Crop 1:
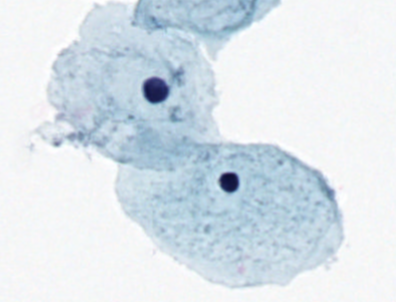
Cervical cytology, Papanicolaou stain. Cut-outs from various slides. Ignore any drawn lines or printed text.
Seen here: superficial squamous cell(s) (category: normal cellular component).
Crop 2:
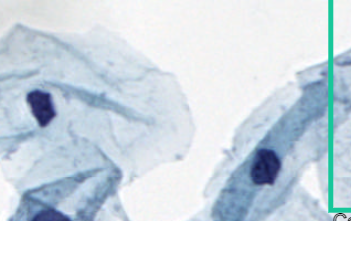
Intermediate squamous cell(s).
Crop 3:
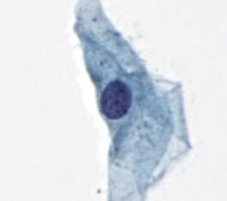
Intermediate squamous cell(s).
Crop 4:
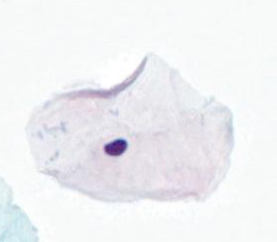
Superficial squamous cell(s). Category: normal cellular component.
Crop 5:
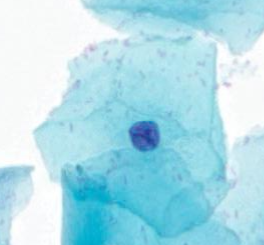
Interpretation: intermediate squamous cell(s).
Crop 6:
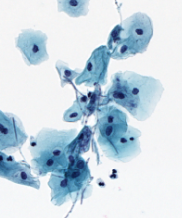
Candida spp. Category: organism.
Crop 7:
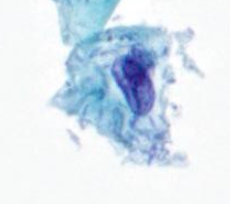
Interpretation: intermediate squamous cell(s).
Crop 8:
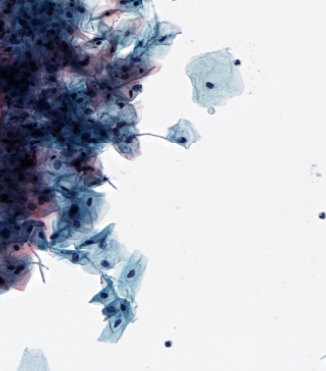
Interpretation: Candida spp.